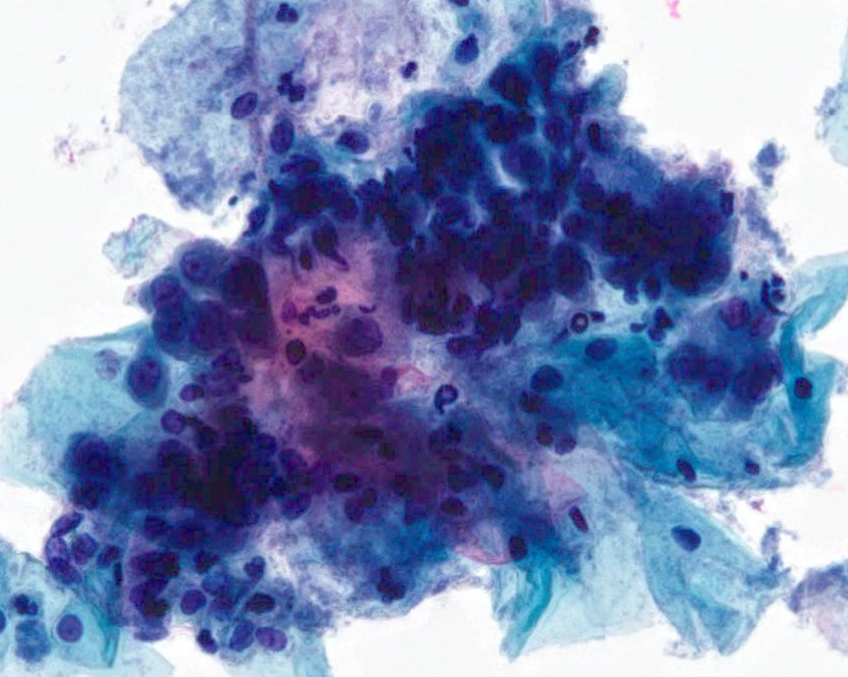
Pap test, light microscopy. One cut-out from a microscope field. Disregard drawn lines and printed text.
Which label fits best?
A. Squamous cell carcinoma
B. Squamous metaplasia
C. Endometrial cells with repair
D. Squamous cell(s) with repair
B. Squamous metaplasia